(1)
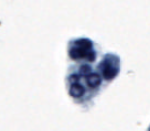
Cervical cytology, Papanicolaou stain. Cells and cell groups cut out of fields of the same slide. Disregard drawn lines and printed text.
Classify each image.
The finding here is polymorphonuclear neutrophil(s).
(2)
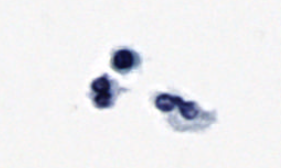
Polymorphonuclear neutrophil(s).
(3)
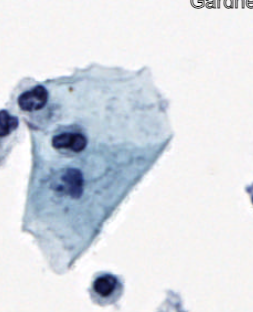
Seen here: Gardnerella vaginalis (category: organism).